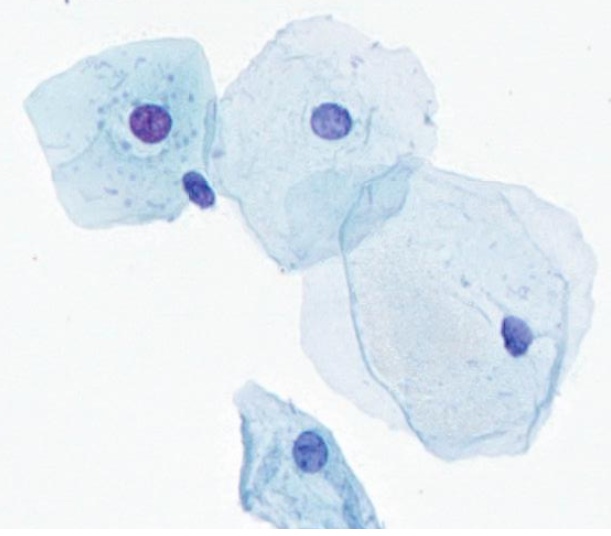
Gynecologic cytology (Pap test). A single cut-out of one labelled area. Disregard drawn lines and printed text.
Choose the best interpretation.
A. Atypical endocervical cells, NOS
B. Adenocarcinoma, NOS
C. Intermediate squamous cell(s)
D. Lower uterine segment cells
C. Intermediate squamous cell(s)